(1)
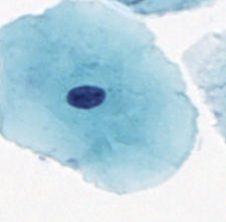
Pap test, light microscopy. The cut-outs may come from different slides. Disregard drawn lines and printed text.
Interpretation: superficial squamous cell(s).
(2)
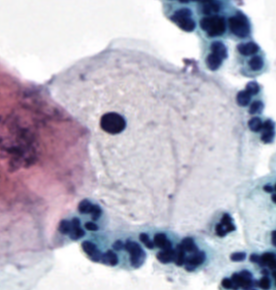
The finding here is superficial squamous cell(s).
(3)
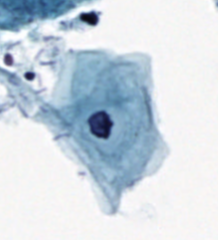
The finding here is superficial squamous cell(s).